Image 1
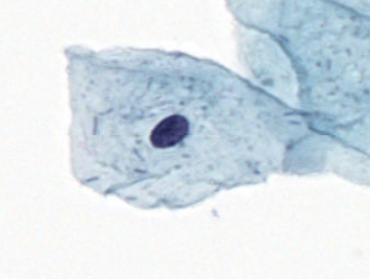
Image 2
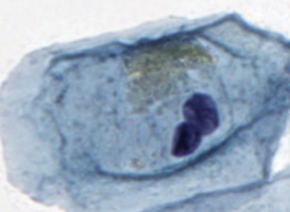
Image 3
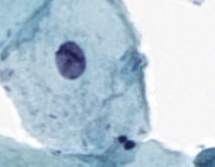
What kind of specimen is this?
Cervical cytology, Papanicolaou stain.
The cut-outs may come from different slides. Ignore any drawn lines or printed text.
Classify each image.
Image 1: intermediate squamous cell(s)
Image 2: intermediate squamous cell(s)
Image 3: intermediate squamous cell(s)